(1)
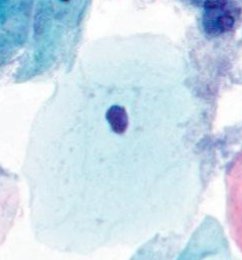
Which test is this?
Gynecologic cytology (Pap test).
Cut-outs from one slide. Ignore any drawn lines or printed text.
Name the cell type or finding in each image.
Interpretation: superficial squamous cell(s).
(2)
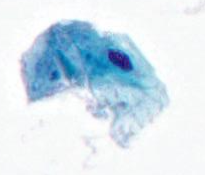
Read as intermediate squamous cell(s).
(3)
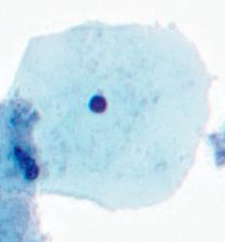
Superficial squamous cell(s). Category: normal cellular component.
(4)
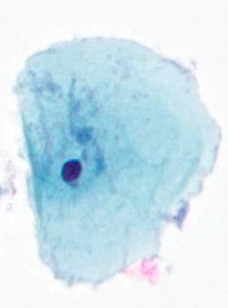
The finding here is superficial squamous cell(s).
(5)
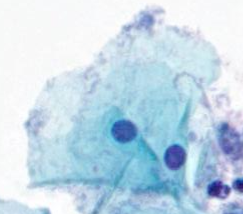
Intermediate squamous cell(s).